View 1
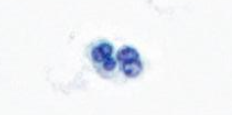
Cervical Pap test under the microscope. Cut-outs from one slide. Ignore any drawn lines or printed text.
Finding: polymorphonuclear neutrophil(s)
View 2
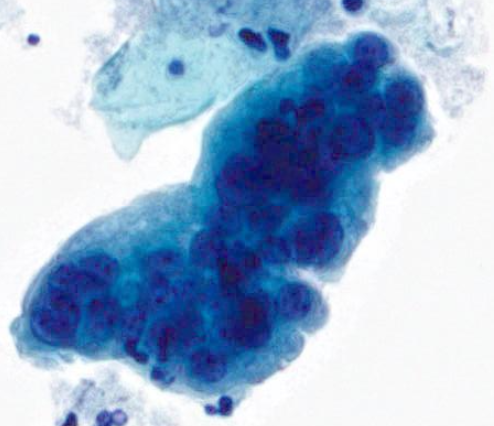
Finding: endocervical cell(s)
Category: normal cellular component
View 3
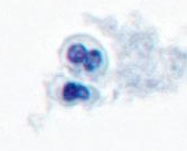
Finding: polymorphonuclear neutrophil(s)
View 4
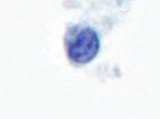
Finding: histiocyte(s)